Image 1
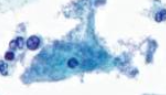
Papanicolaou-stained cervical cytology.
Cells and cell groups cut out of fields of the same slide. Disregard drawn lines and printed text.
Gardnerella vaginalis (shift in flora suggestive of bacterial vaginosis).
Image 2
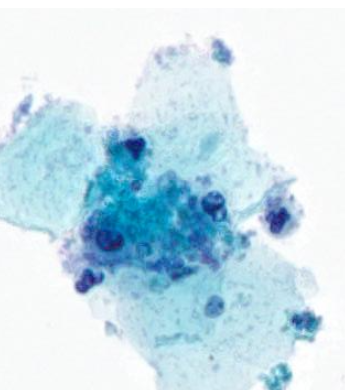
Read as Gardnerella vaginalis (shift in flora suggestive of bacterial vaginosis).
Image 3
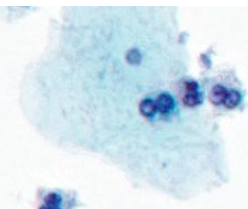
Read as superficial squamous cell(s).
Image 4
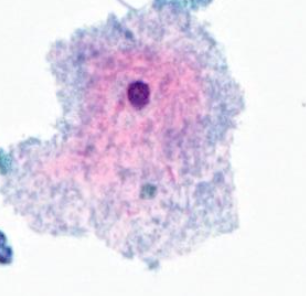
This shows Gardnerella vaginalis (shift in flora suggestive of bacterial vaginosis).
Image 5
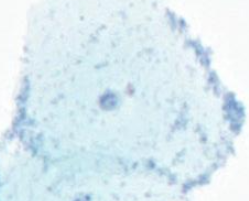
Superficial squamous cell(s). Category: normal cellular component.
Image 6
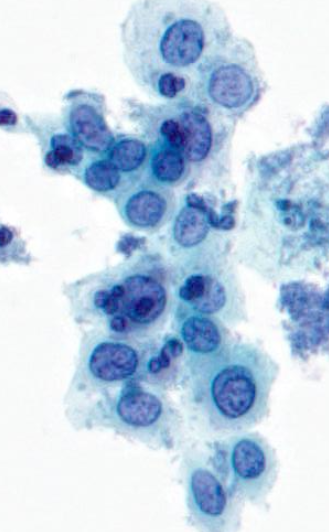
HSIL.
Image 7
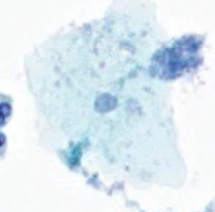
Read as Gardnerella vaginalis (shift in flora suggestive of bacterial vaginosis).
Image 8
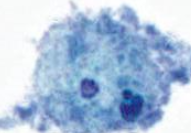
Interpretation: Gardnerella vaginalis (shift in flora suggestive of bacterial vaginosis).